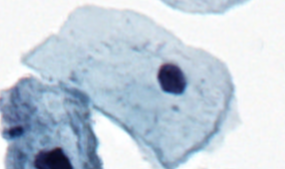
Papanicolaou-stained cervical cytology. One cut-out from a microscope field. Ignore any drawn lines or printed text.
The finding here is intermediate squamous cell(s).